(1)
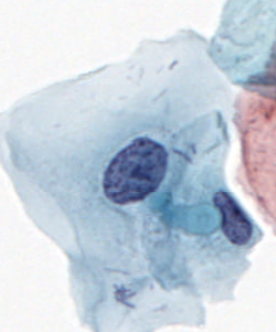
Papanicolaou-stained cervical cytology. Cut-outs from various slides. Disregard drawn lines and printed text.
Finding: ASC-US
Category: epithelial cell abnormality, squamous
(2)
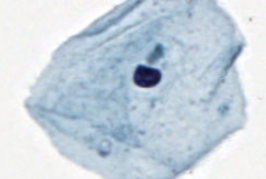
Finding: intermediate squamous cell(s)
Category: normal cellular component
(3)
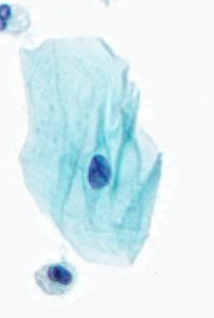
Finding: intermediate squamous cell(s)
Category: normal cellular component